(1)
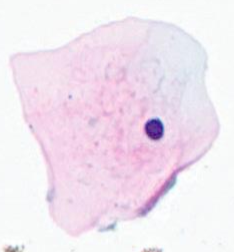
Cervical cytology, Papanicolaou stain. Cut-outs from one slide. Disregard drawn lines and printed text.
Interpretation: superficial squamous cell(s).
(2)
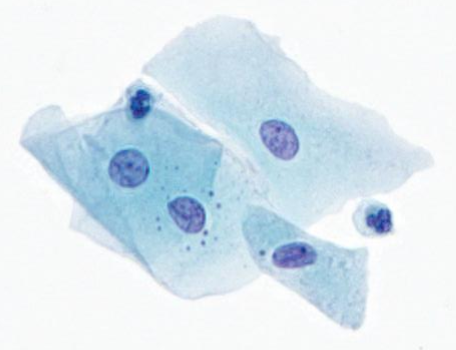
This shows ASC-US.
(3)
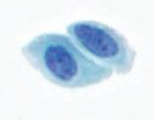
This shows HSIL.
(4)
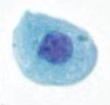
This shows atypical squamous cells, cannot exclude HSIL (ASC-H).
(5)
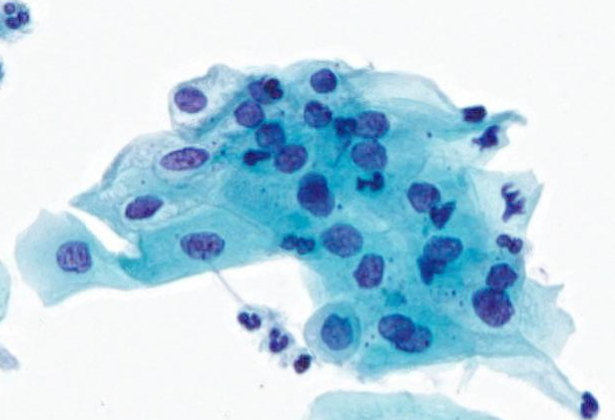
The finding here is squamous metaplasia.
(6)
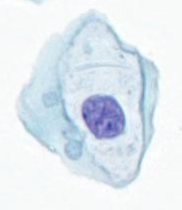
Read as low-grade squamous intraepithelial lesion (LSIL).